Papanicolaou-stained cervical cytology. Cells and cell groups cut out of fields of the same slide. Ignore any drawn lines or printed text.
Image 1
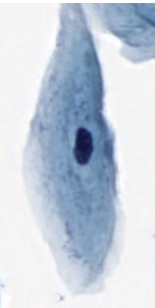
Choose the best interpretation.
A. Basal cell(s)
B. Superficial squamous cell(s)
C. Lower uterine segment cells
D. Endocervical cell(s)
B. Superficial squamous cell(s)
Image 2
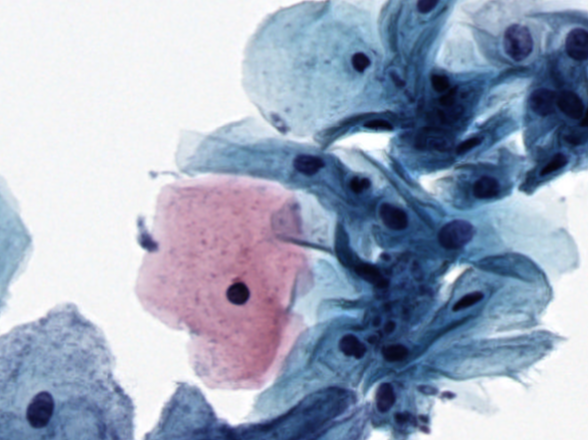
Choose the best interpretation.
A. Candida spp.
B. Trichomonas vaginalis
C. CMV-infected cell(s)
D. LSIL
A. Candida spp.
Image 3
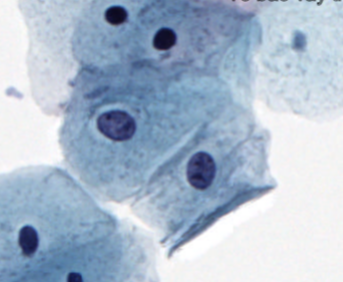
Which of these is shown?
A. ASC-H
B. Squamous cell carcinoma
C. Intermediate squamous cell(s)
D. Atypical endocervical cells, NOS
C. Intermediate squamous cell(s)